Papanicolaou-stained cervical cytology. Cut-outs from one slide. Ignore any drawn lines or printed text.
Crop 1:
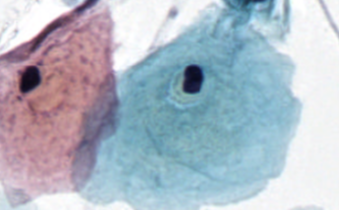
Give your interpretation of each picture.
Read as superficial squamous cell(s).
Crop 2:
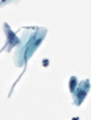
Read as Candida spp.
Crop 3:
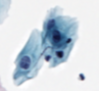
Interpretation: Candida spp.
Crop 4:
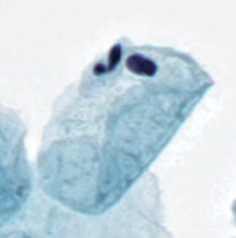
Superficial squamous cell(s).
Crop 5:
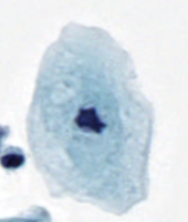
Superficial squamous cell(s).
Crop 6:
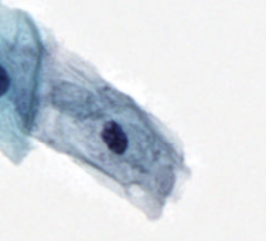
This shows superficial squamous cell(s).
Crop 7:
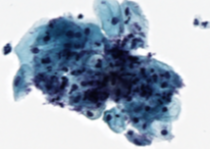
Candida spp.
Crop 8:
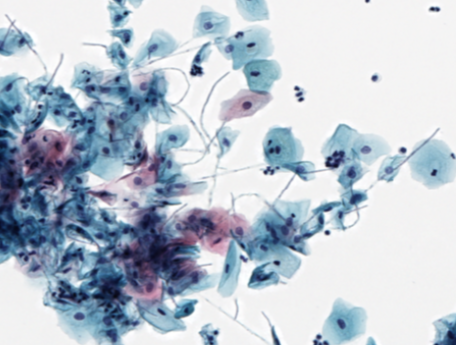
This shows Candida spp.